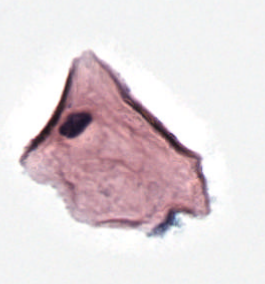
Gynecologic cytology (Pap test).
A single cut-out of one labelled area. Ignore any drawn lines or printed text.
{"finding": "superficial squamous cell(s)", "category": "normal cellular component"}